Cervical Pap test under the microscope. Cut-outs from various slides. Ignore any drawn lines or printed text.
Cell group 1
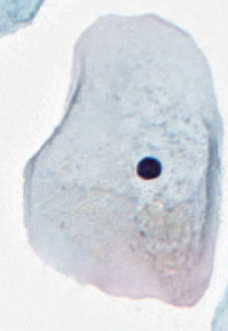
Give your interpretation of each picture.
This shows superficial squamous cell(s).
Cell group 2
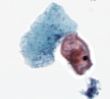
Read as superficial squamous cell(s).